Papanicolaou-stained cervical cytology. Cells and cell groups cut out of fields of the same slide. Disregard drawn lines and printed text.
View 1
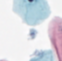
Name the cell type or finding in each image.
Seen here: Trichomonas vaginalis (category: organism).
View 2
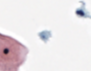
Seen here: Trichomonas vaginalis (category: organism).